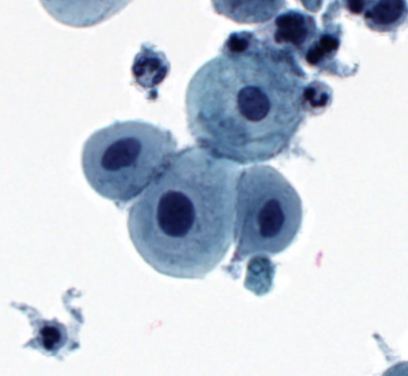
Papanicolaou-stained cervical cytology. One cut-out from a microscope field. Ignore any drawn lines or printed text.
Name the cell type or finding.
Squamous metaplasia.